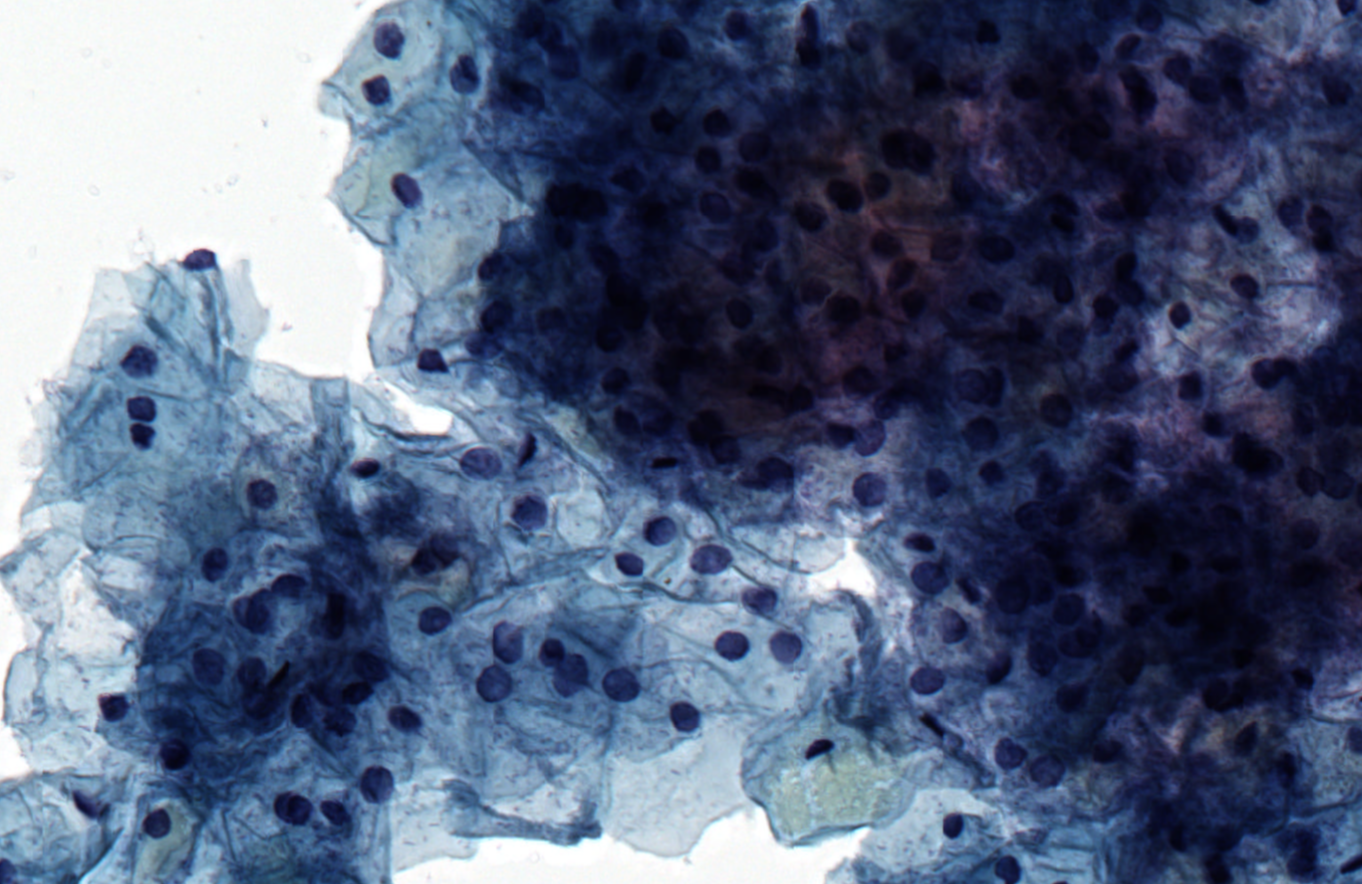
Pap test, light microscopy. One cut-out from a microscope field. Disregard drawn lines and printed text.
This shows Gardnerella vaginalis (shift in flora suggestive of bacterial vaginosis).